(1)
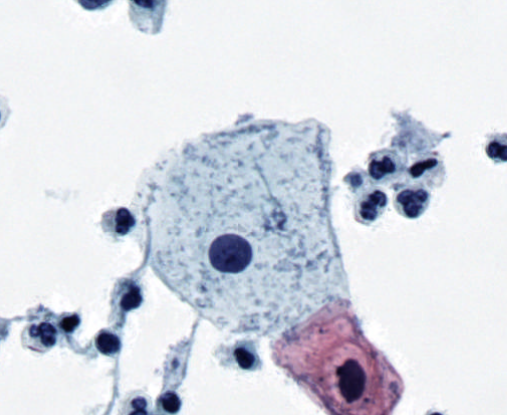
Cervical cytology, Papanicolaou stain.
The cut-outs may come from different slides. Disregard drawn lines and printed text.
Finding: intermediate squamous cell(s)
Category: normal cellular component
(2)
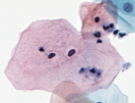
Finding: superficial squamous cell(s)
Category: normal cellular component
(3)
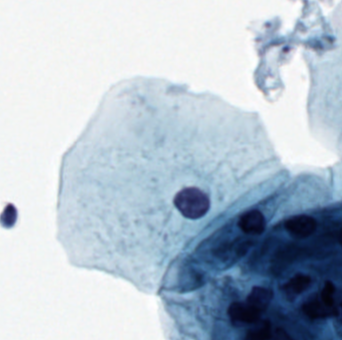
Finding: intermediate squamous cell(s)
Category: normal cellular component
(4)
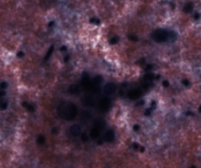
Finding: squamous cell carcinoma (SCC)
Category: epithelial cell abnormality, squamous
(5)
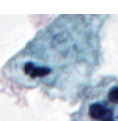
Finding: intermediate squamous cell(s)
Category: normal cellular component
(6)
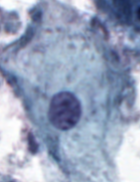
Finding: intermediate squamous cell(s)
Category: normal cellular component
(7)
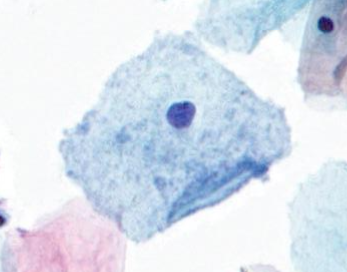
Finding: intermediate squamous cell(s)
Category: normal cellular component
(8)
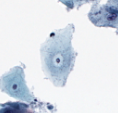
Finding: squamous cell(s) with a perinuclear halo